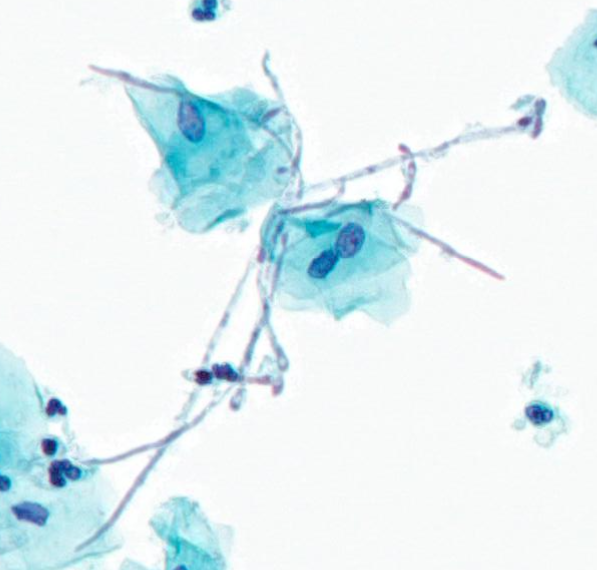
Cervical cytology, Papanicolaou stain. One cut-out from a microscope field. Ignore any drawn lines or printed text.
Read as Candida spp.